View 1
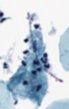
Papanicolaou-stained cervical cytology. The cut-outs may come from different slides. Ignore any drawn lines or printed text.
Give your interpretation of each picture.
Candida spp. Category: organism.
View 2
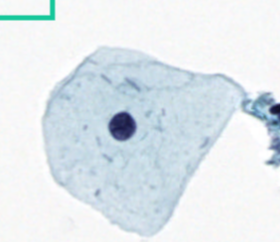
Interpretation: intermediate squamous cell(s).
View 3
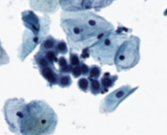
Seen here: squamous metaplasia (category: non-neoplastic finding).